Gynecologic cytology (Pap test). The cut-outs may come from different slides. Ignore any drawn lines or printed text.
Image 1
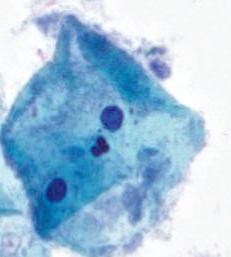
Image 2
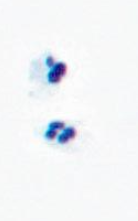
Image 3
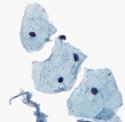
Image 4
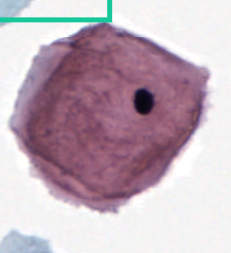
Image 1: Gardnerella vaginalis (shift in flora suggestive of bacterial vaginosis)
Image 2: neutrophil(s)
Image 3: superficial squamous cell(s)
Image 4: superficial squamous cell(s)